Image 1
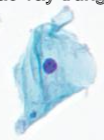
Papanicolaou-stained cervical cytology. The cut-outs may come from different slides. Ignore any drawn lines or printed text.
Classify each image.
The finding here is intermediate squamous cell(s).
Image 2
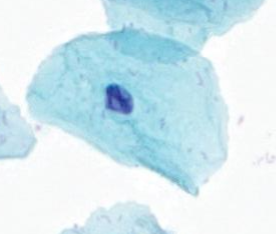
Interpretation: intermediate squamous cell(s).
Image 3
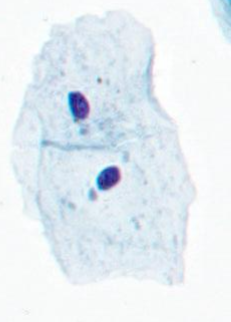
Seen here: superficial squamous cell(s) (category: normal cellular component).
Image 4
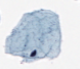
Intermediate squamous cell(s). Category: normal cellular component.
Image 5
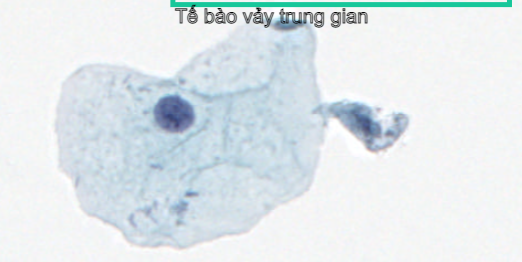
Seen here: intermediate squamous cell(s) (category: normal cellular component).
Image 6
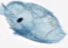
Superficial squamous cell(s).
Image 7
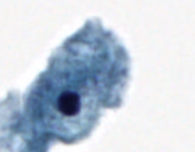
The finding here is superficial squamous cell(s).
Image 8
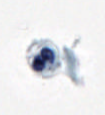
Interpretation: polymorphonuclear neutrophil(s).